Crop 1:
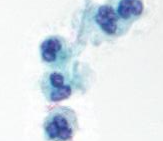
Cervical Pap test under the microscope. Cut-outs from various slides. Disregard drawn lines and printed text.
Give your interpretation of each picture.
Interpretation: polymorphonuclear neutrophil(s).
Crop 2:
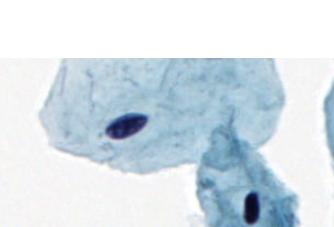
Seen here: intermediate squamous cell(s) (category: normal cellular component).
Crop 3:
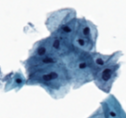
The finding here is intermediate squamous cell(s).
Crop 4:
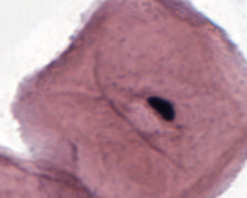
Read as superficial squamous cell(s).
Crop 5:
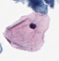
Read as superficial squamous cell(s).